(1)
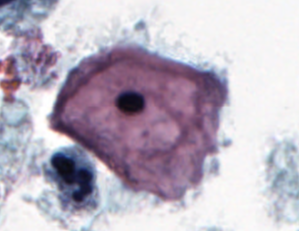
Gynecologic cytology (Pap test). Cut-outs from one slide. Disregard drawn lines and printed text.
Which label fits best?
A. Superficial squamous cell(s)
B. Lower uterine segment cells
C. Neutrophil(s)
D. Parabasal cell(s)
A. Superficial squamous cell(s)
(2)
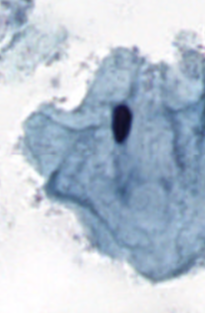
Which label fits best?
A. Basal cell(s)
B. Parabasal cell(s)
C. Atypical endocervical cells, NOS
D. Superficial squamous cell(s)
D. Superficial squamous cell(s)